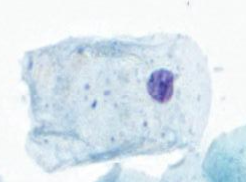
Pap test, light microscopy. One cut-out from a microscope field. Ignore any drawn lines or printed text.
Intermediate squamous cell(s). Category: normal cellular component.